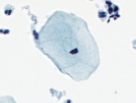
Gynecologic cytology (Pap test).
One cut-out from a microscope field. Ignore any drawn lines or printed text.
Superficial squamous cell(s).